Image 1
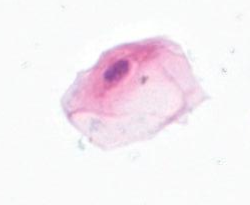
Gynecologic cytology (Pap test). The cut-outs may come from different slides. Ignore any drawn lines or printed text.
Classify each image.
Read as superficial squamous cell(s).
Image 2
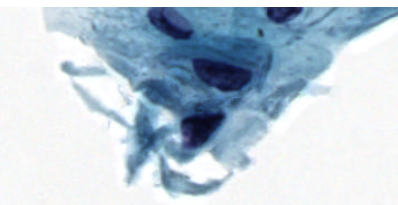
This shows atypical squamous cells of undetermined significance (ASC-US).
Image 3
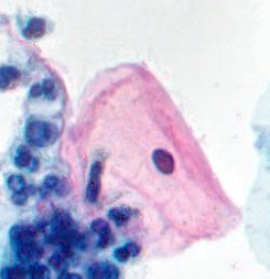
The finding here is superficial squamous cell(s).
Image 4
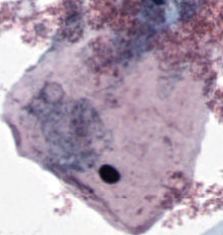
Superficial squamous cell(s).
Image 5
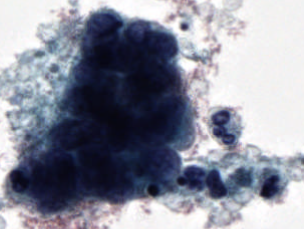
The finding here is adenocarcinoma, NOS.